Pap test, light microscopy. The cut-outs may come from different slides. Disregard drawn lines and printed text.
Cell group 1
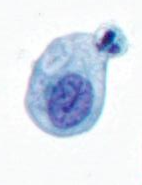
ASC-H. Category: epithelial cell abnormality, squamous.
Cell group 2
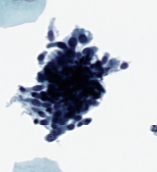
The finding here is endocervical cell(s).
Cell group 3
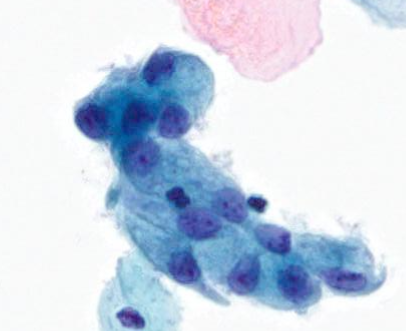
Endocervical cells with repair.
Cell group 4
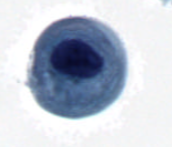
Read as parabasal cell(s).
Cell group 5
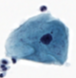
Interpretation: atypical squamous cells of undetermined significance (ASC-US).